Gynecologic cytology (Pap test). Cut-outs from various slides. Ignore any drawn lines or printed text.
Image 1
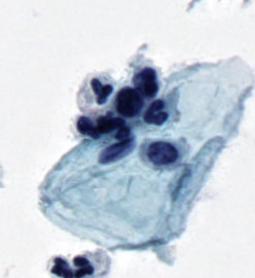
Finding: intermediate squamous cell(s)
Category: normal cellular component
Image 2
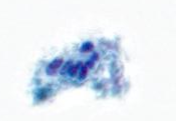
Finding: polymorphonuclear neutrophil(s)
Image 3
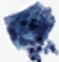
Finding: Gardnerella vaginalis
Category: organism
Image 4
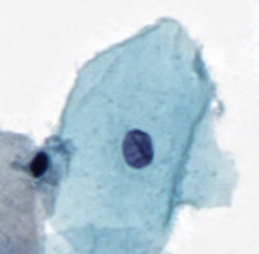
Finding: intermediate squamous cell(s)
Category: normal cellular component